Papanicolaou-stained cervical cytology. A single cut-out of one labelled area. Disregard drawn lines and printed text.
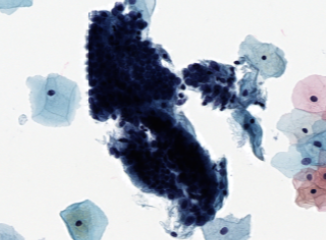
Read as endocervical cell(s).